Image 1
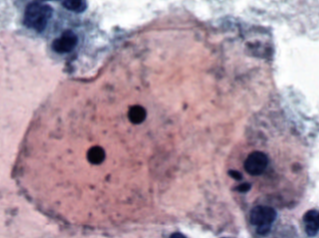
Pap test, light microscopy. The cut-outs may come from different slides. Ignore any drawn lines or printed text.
Superficial squamous cell(s).
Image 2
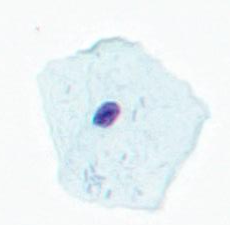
This shows intermediate squamous cell(s).
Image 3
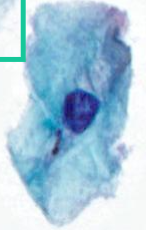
ASC-US.
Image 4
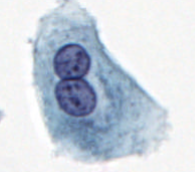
Read as LSIL.
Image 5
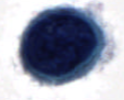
ASC-H.